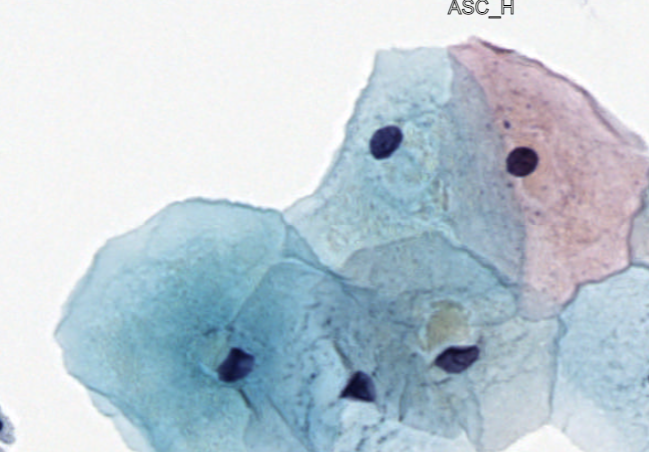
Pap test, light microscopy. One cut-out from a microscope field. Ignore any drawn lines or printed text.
Intermediate squamous cell(s).